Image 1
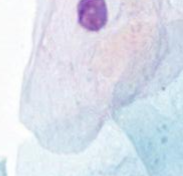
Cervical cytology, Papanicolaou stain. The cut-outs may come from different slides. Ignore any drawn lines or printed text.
Finding: intermediate squamous cell(s)
Category: normal cellular component
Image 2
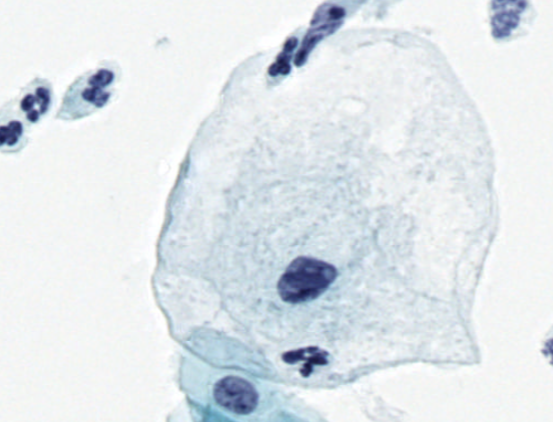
Finding: intermediate squamous cell(s)
Category: normal cellular component
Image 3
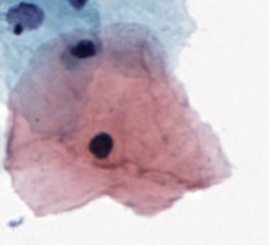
Finding: superficial squamous cell(s)
Category: normal cellular component